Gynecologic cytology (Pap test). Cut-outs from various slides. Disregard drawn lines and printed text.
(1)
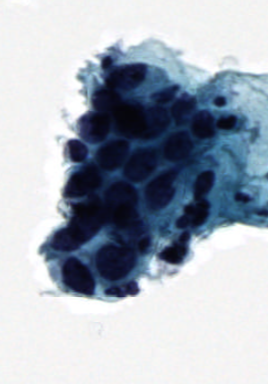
Endocervical cell(s).
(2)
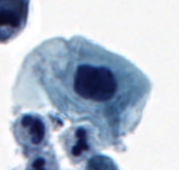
This shows squamous metaplasia.
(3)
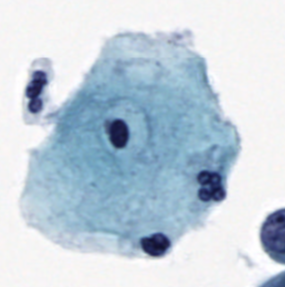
This shows superficial squamous cell(s).
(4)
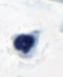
This shows neutrophil(s).
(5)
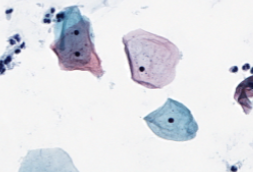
The finding here is superficial squamous cell(s).